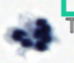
Gynecologic cytology (Pap test).
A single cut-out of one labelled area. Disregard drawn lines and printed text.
This shows neutrophil(s).